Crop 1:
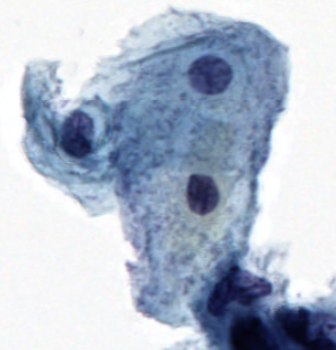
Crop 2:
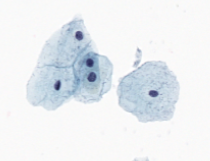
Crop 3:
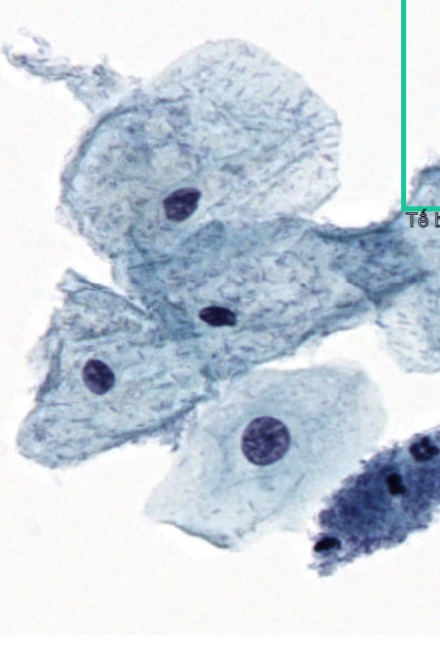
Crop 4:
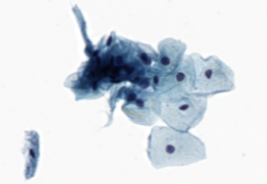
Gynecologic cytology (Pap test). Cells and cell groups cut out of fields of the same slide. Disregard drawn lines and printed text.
Crop 1: intermediate squamous cell(s)
Crop 2: intermediate squamous cell(s)
Crop 3: intermediate squamous cell(s)
Crop 4: intermediate squamous cell(s)